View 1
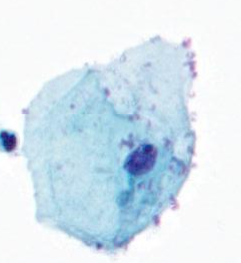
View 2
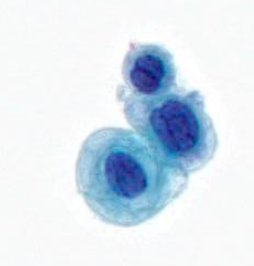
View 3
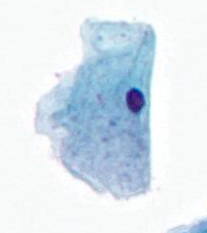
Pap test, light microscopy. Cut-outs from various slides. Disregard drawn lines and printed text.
View 1: intermediate squamous cell(s)
View 2: high-grade squamous intraepithelial lesion (HSIL)
View 3: superficial squamous cell(s)